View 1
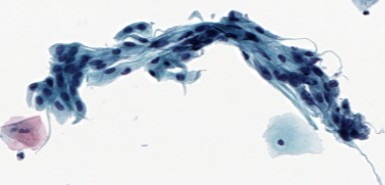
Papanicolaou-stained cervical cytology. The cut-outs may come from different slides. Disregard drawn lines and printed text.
{"finding": "endocervical cell(s)", "category": "normal cellular component"}
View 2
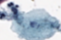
{"finding": "intermediate squamous cell(s)", "category": "normal cellular component"}
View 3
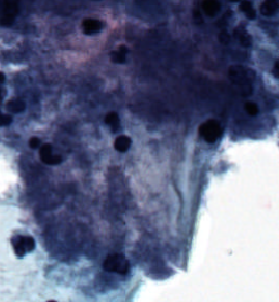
{"finding": "Gardnerella vaginalis", "category": "organism"}
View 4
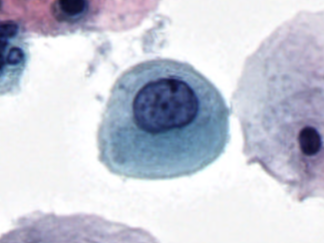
{"finding": "parabasal cell(s)", "category": "normal cellular component"}
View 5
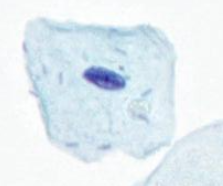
{"finding": "intermediate squamous cell(s)", "category": "normal cellular component"}
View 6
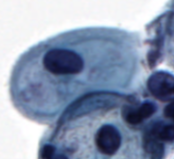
{"finding": "squamous metaplasia", "category": "non-neoplastic finding"}